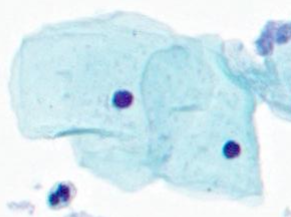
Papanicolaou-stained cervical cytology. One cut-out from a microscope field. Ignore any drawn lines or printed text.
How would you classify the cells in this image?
Interpretation: superficial squamous cell(s).